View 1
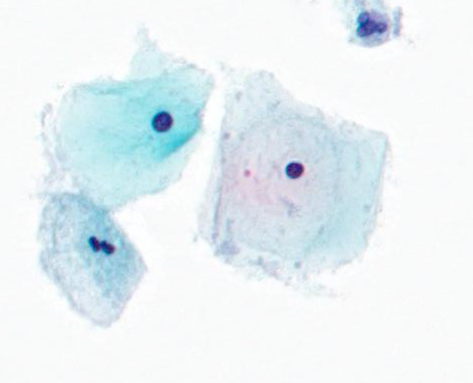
Gynecologic cytology (Pap test).
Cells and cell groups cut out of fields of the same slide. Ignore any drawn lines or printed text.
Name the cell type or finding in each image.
This shows superficial squamous cell(s).
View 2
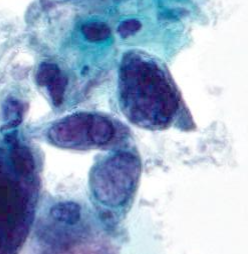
This shows cellular changes consistent with herpes simplex virus.
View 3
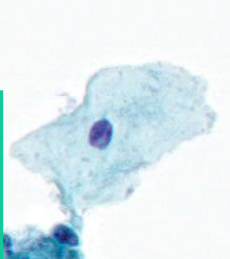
Intermediate squamous cell(s).
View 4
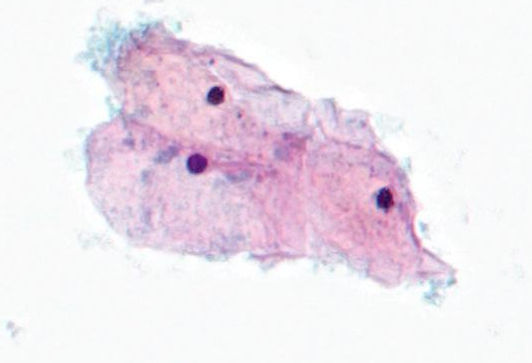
This shows superficial squamous cell(s).
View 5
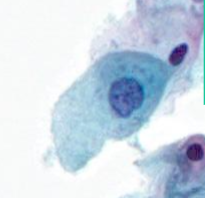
The finding here is squamous metaplasia.